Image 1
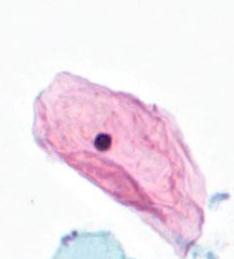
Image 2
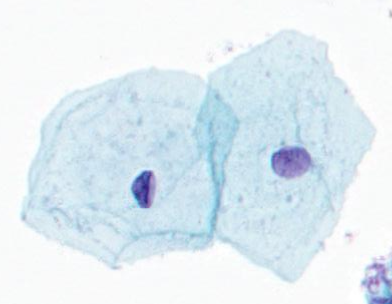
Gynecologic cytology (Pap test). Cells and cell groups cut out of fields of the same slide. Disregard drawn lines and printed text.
{"image_1": "superficial squamous cell(s)", "image_2": "intermediate squamous cell(s)"}